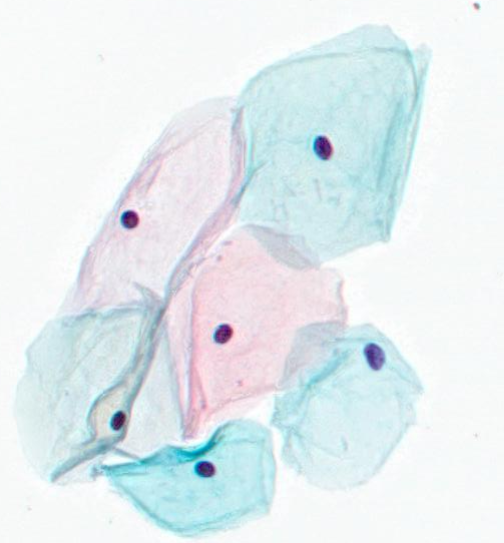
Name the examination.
Gynecologic cytology (Pap test).
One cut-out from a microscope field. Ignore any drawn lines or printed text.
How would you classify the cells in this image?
Interpretation: superficial squamous cell(s).